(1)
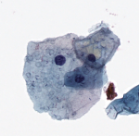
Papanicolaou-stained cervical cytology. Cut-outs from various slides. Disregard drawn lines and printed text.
Intermediate squamous cell(s). Category: normal cellular component.
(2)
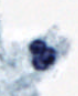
This shows neutrophil(s).
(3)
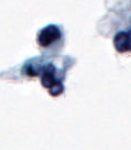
Read as neutrophil(s).
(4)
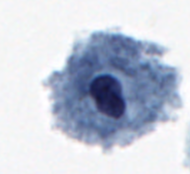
Seen here: Gardnerella vaginalis (category: organism).
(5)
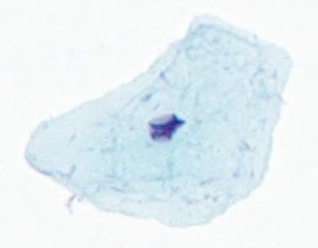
Intermediate squamous cell(s).
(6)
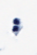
This shows neutrophil(s).